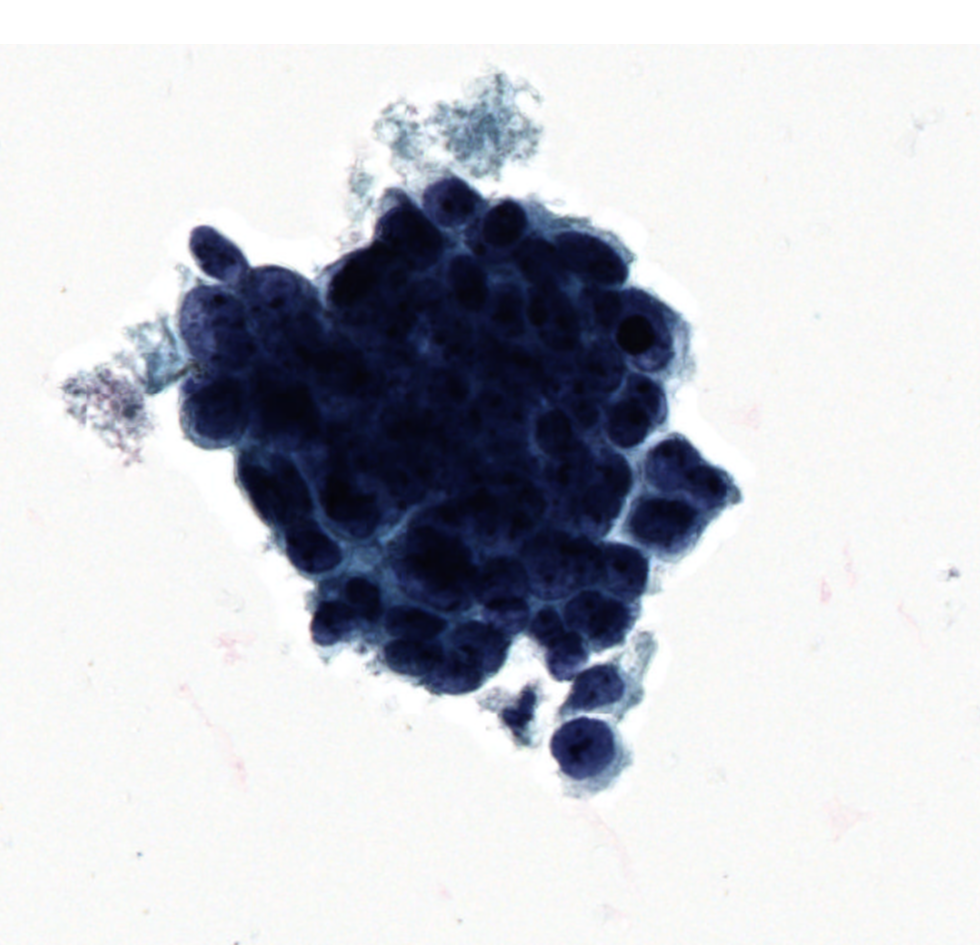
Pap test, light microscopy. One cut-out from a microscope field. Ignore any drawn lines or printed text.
Endometrial cells.